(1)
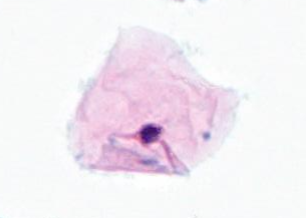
Gynecologic cytology (Pap test).
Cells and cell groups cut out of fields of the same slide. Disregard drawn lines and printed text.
The finding here is superficial squamous cell(s).
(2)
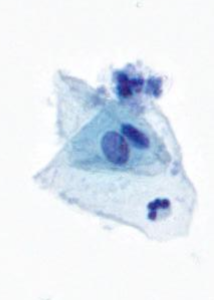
Seen here: intermediate squamous cell(s) (category: normal cellular component).
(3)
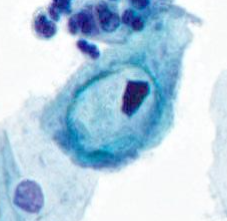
ASC-US. Category: epithelial cell abnormality, squamous.
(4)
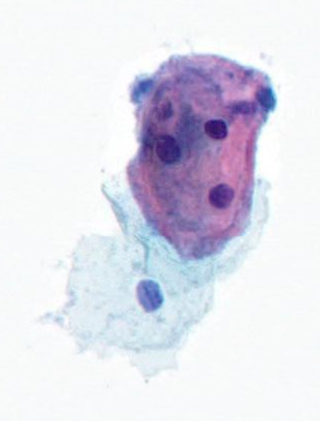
This shows superficial squamous cell(s).
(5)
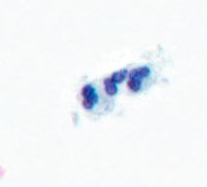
Polymorphonuclear neutrophil(s).
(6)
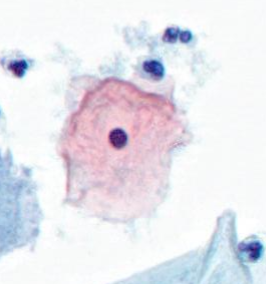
The finding here is superficial squamous cell(s).